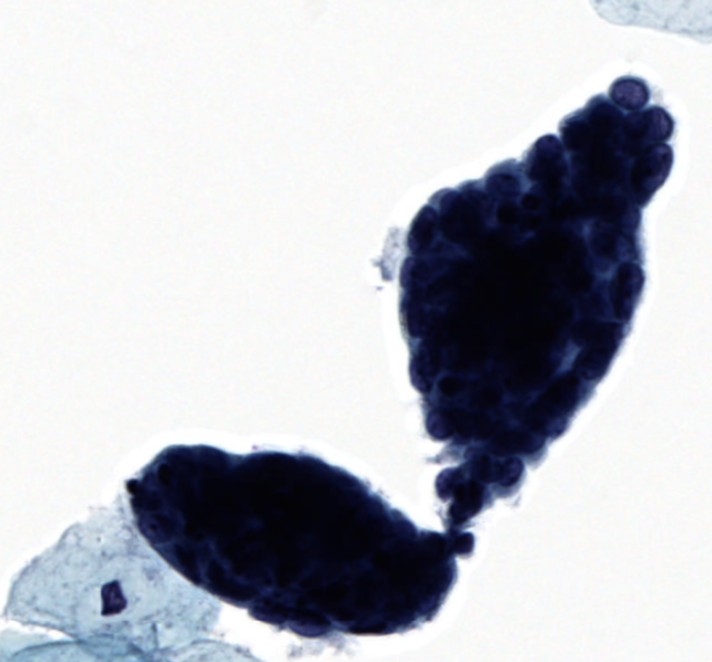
Cervical Pap test under the microscope.
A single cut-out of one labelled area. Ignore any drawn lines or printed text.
Interpretation: endometrial cells.